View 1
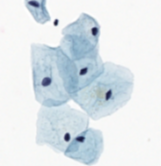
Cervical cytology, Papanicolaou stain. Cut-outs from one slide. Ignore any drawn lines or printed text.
Intermediate squamous cell(s). Category: normal cellular component.
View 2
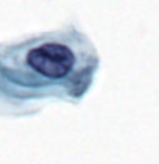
Interpretation: intermediate squamous cell(s).
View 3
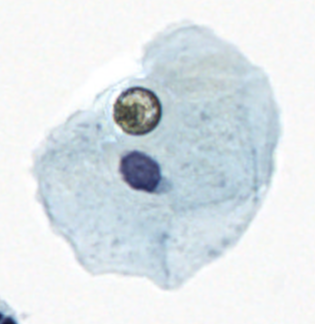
Read as intermediate squamous cell(s).
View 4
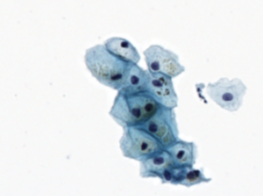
Read as intermediate squamous cell(s).
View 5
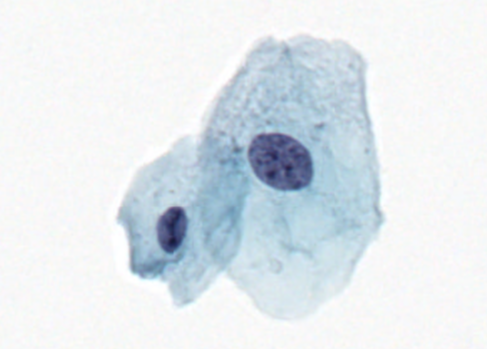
Interpretation: atypical squamous cells of undetermined significance (ASC-US).
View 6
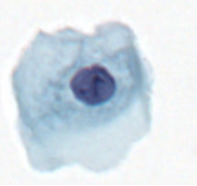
This shows intermediate squamous cell(s).
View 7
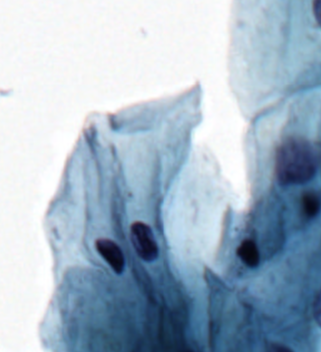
Seen here: intermediate squamous cell(s) (category: normal cellular component).
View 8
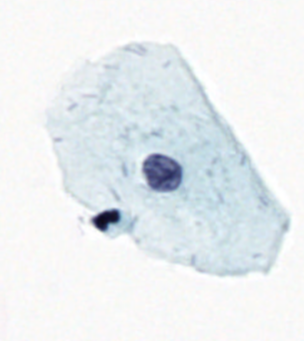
This shows intermediate squamous cell(s).